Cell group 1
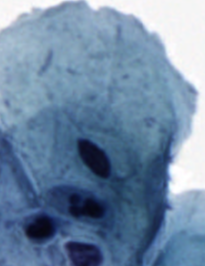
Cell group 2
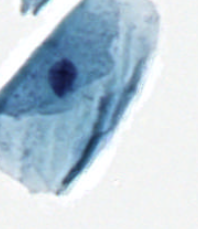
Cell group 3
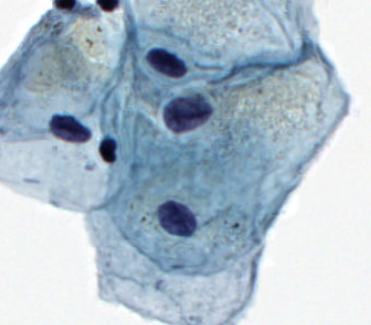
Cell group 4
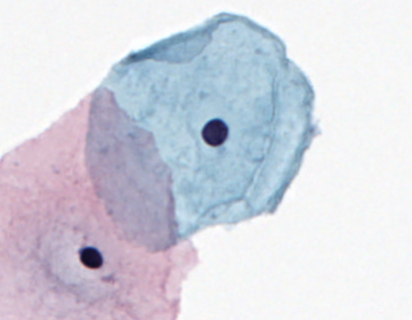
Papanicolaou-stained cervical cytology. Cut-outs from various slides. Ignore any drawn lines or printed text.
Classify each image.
Cell group 1: superficial squamous cell(s)
Cell group 2: intermediate squamous cell(s)
Cell group 3: intermediate squamous cell(s)
Cell group 4: superficial squamous cell(s)